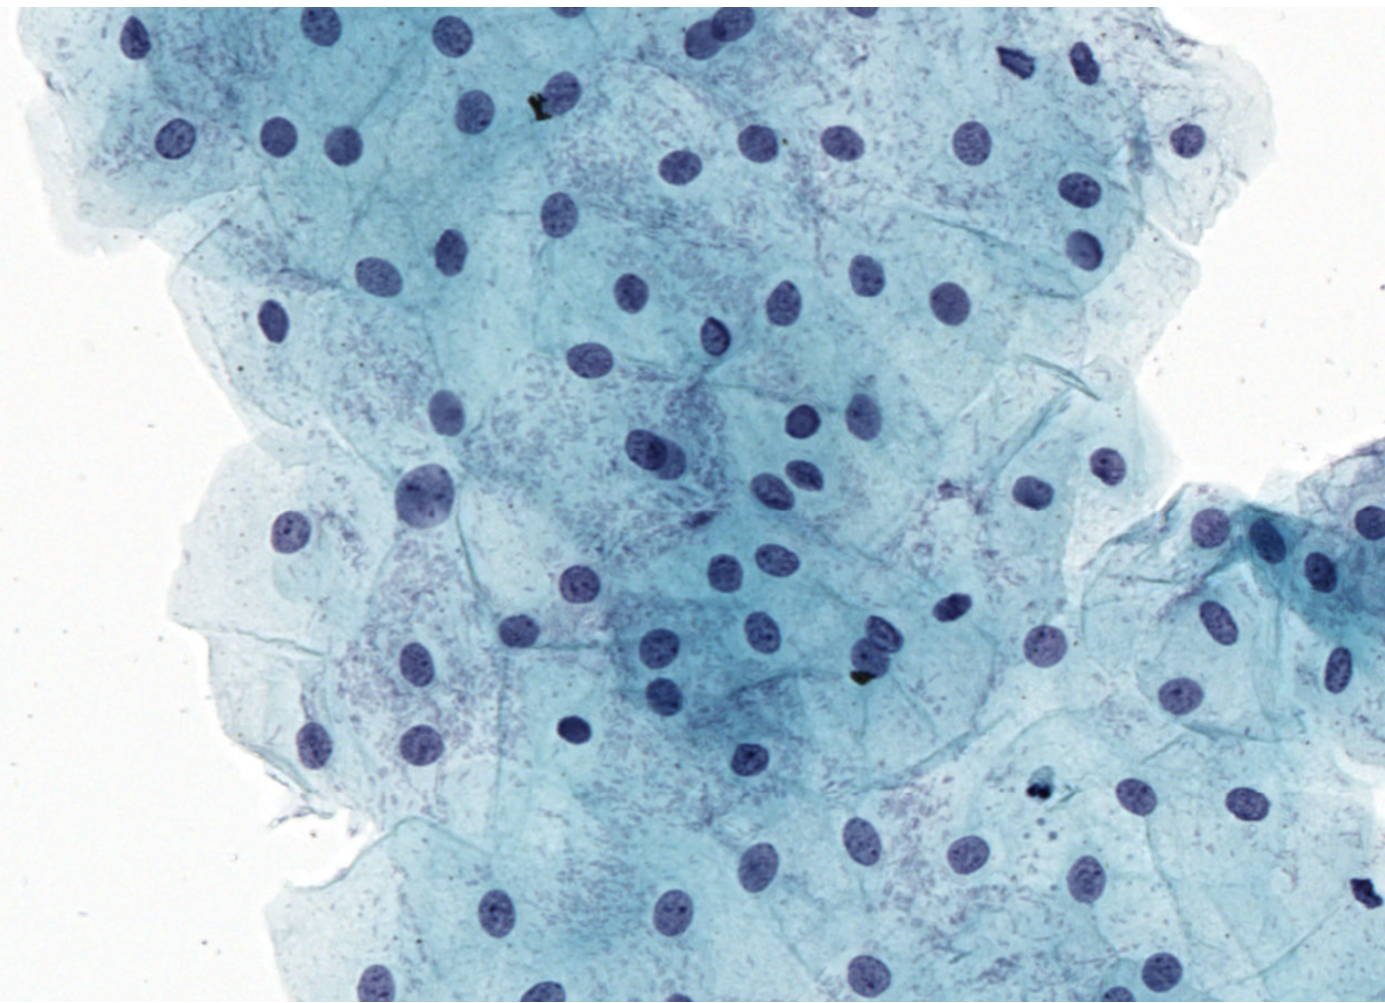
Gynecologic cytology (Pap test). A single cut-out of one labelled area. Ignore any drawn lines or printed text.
Interpretation: intermediate squamous cell(s).